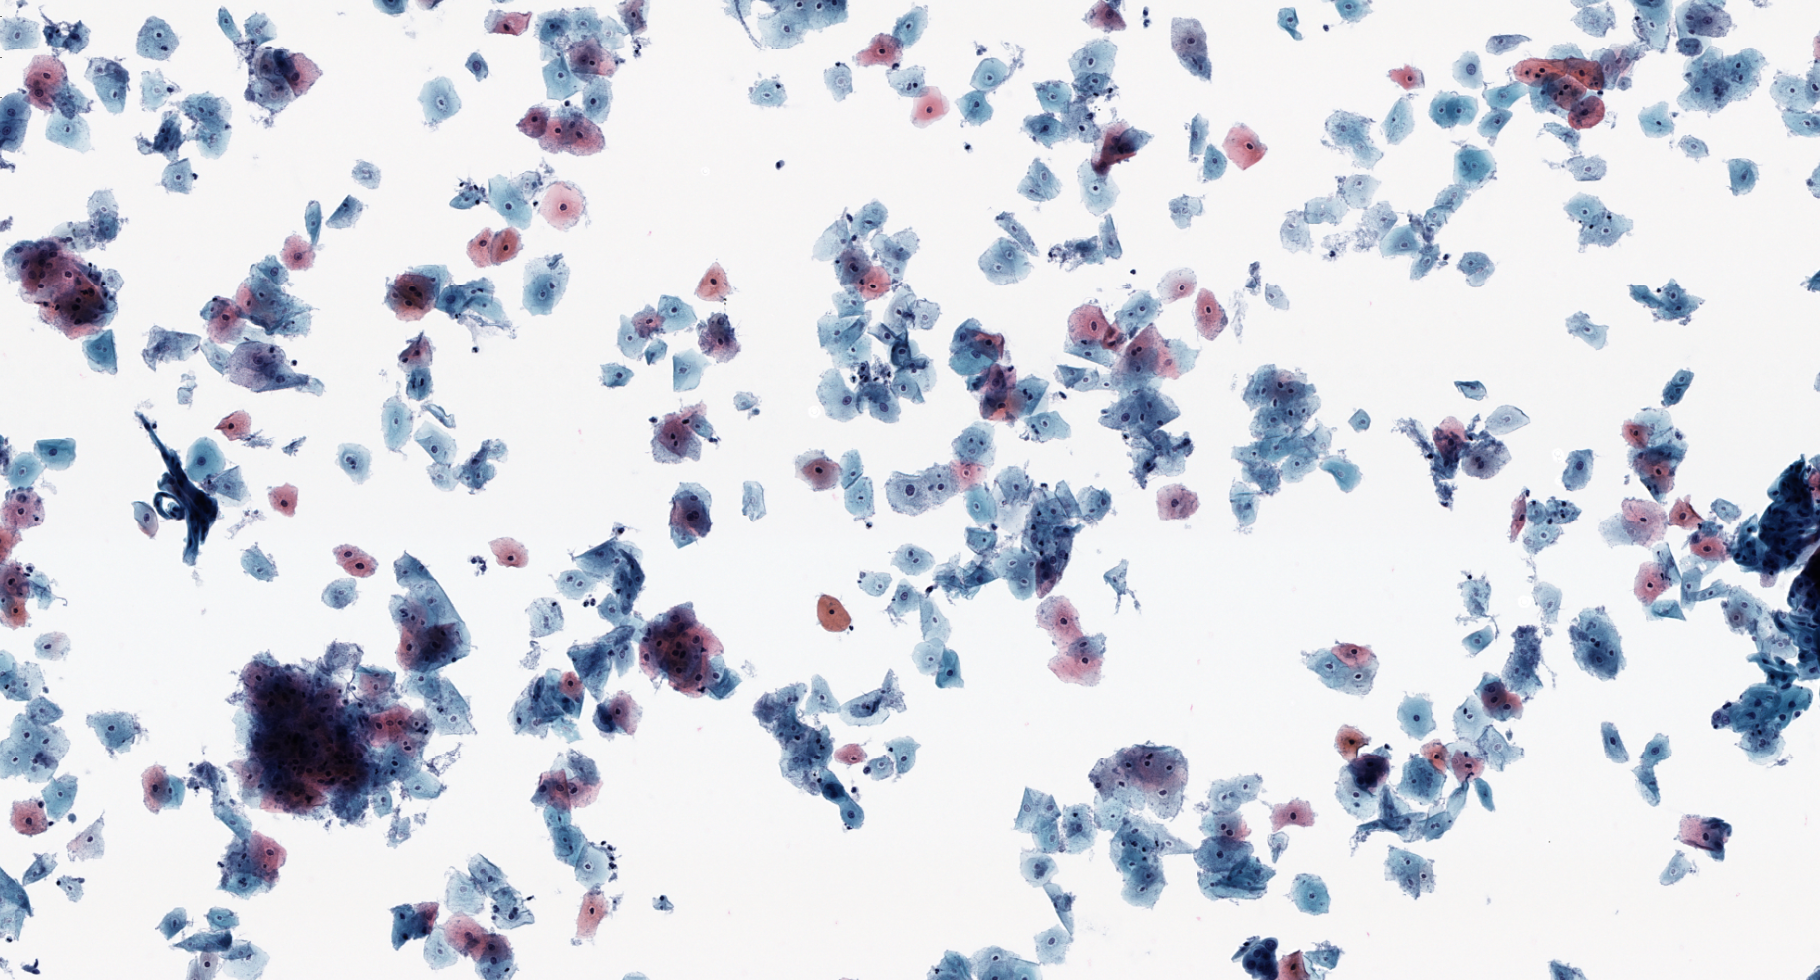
Gynecologic cytology (Pap test).
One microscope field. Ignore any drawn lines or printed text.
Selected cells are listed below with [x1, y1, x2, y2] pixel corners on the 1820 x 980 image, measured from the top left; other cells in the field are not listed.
- [396, 61, 491, 149]: squamous cell(s) with a perinuclear halo
- [551, 835, 637, 908]: squamous cell(s) with a perinuclear halo
- [867, 454, 956, 531]: atypical squamous cells of undetermined significance (ASC-US)
- [960, 228, 1052, 301]: squamous cell(s) with a perinuclear halo
- [1546, 174, 1649, 272]: squamous cell(s) with a perinuclear halo